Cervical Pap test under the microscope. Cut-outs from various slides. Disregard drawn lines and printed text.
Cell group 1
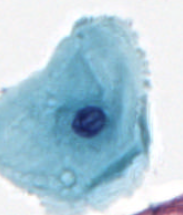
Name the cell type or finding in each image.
Read as intermediate squamous cell(s).
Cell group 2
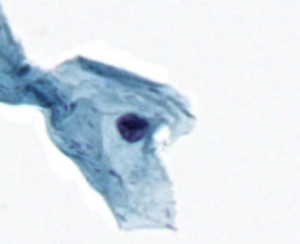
Seen here: intermediate squamous cell(s) (category: normal cellular component).
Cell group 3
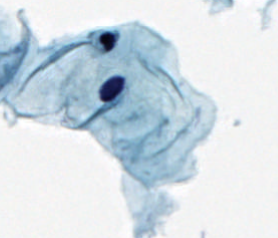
Read as intermediate squamous cell(s).
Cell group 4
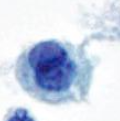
The finding here is cellular changes consistent with herpes simplex virus.
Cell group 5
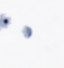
The finding here is Trichomonas vaginalis.
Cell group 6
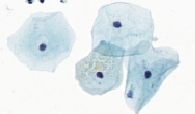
This shows superficial squamous cell(s).
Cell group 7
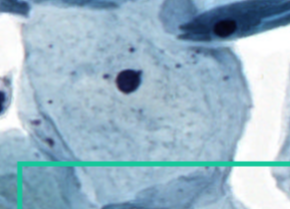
This shows intermediate squamous cell(s).
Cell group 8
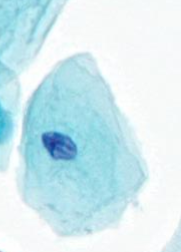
The finding here is intermediate squamous cell(s).